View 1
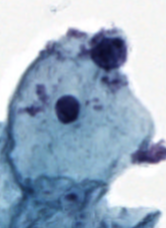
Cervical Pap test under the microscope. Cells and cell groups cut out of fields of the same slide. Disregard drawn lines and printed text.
Seen here: intermediate squamous cell(s) (category: normal cellular component).
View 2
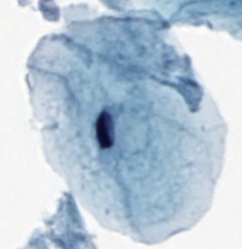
Seen here: intermediate squamous cell(s) (category: normal cellular component).
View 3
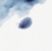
Interpretation: Trichomonas vaginalis.
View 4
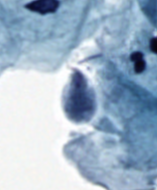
Seen here: Trichomonas vaginalis (category: organism).
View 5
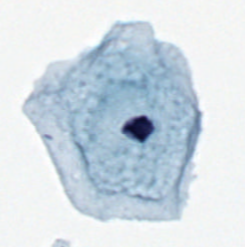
Seen here: intermediate squamous cell(s) (category: normal cellular component).